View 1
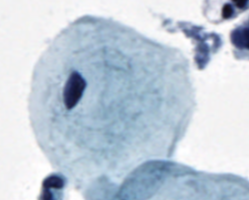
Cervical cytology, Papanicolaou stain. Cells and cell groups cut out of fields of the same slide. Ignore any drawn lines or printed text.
Superficial squamous cell(s). Category: normal cellular component.
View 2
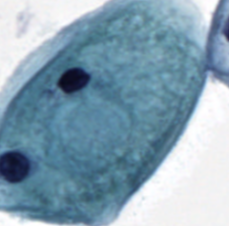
Interpretation: superficial squamous cell(s).
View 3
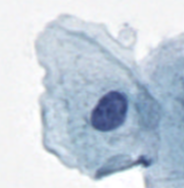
Seen here: intermediate squamous cell(s) (category: normal cellular component).
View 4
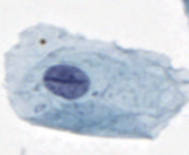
Read as intermediate squamous cell(s).
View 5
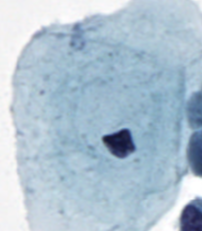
Superficial squamous cell(s).